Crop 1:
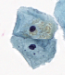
Cervical Pap test under the microscope.
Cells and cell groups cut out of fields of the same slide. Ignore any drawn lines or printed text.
Intermediate squamous cell(s). Category: normal cellular component.
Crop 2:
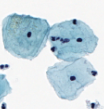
Interpretation: superficial squamous cell(s).